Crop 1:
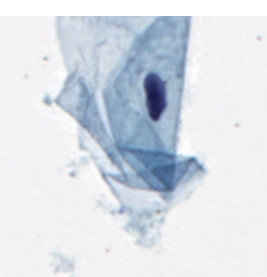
Pap test, light microscopy.
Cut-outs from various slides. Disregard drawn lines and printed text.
Read as intermediate squamous cell(s).
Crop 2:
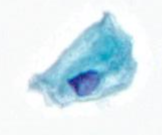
Seen here: atypical squamous cells of undetermined significance (ASC-US) (category: epithelial cell abnormality, squamous).
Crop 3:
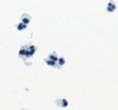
Interpretation: neutrophil(s).
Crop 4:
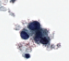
HSIL. Category: epithelial cell abnormality, squamous.
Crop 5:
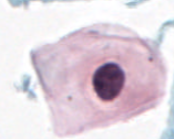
Intermediate squamous cell(s). Category: normal cellular component.
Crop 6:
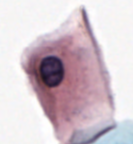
Interpretation: intermediate squamous cell(s).
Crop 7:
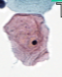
Seen here: superficial squamous cell(s) (category: normal cellular component).
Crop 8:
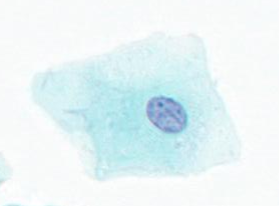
Intermediate squamous cell(s).